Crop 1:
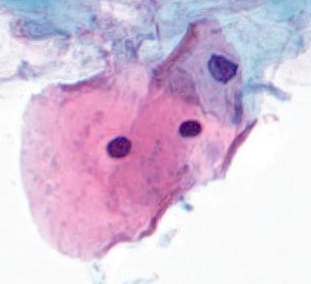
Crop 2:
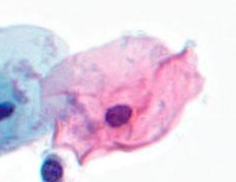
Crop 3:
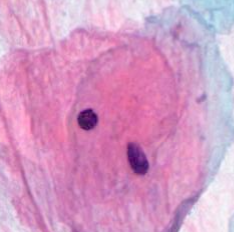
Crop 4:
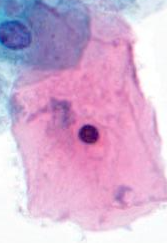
Cervical Pap test under the microscope.
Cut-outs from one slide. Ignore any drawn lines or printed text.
Crop 1: superficial squamous cell(s)
Crop 2: ASC-US
Crop 3: superficial squamous cell(s)
Crop 4: superficial squamous cell(s)